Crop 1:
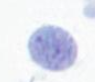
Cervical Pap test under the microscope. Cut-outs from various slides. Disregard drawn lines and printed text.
Interpretation: lymphocyte(s).
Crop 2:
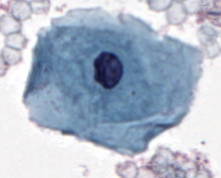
Interpretation: intermediate squamous cell(s).
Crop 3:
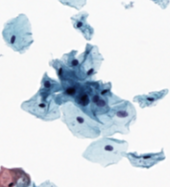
Atypical squamous cells of undetermined significance (ASC-US). Category: epithelial cell abnormality, squamous.
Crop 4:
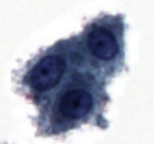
Seen here: atypical glandular cells, not otherwise specified (AGC-NOS) (category: epithelial cell abnormality, glandular).
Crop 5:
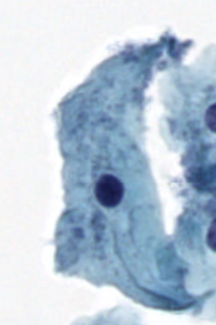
Read as intermediate squamous cell(s).